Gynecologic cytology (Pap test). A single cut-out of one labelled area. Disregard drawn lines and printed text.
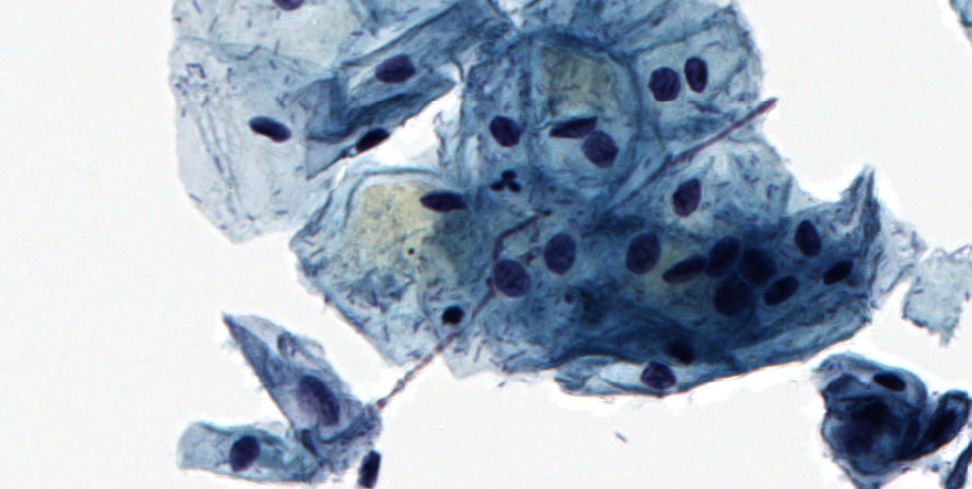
This shows fungal organisms morphologically consistent with Candida spp.